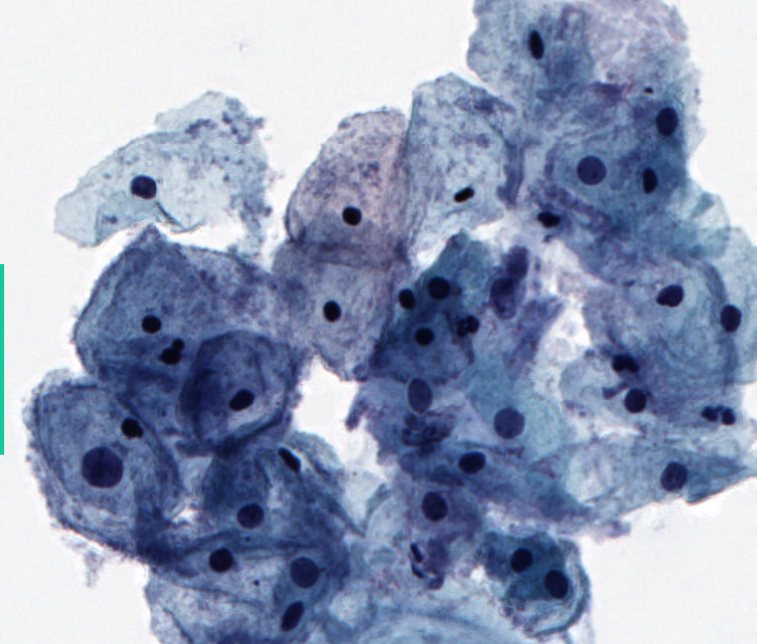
Pap test, light microscopy.
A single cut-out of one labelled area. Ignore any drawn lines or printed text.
Finding: intermediate squamous cell(s)
Category: normal cellular component